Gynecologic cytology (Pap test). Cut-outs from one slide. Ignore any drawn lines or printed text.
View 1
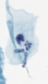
{"finding": "Candida spp.", "category": "organism"}
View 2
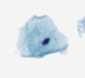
{"finding": "superficial squamous cell(s)", "category": "normal cellular component"}
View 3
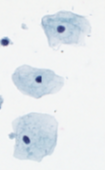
{"finding": "intermediate squamous cell(s)", "category": "normal cellular component"}